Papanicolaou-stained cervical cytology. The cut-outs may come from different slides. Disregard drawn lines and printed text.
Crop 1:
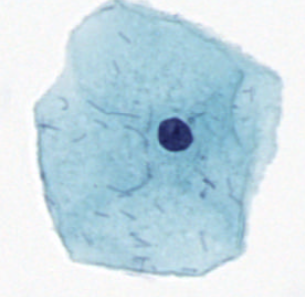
Intermediate squamous cell(s). Category: normal cellular component.
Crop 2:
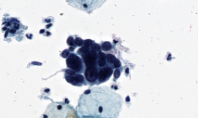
Interpretation: adenocarcinoma, NOS.
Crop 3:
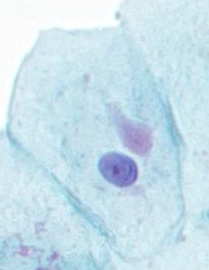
This shows intermediate squamous cell(s).
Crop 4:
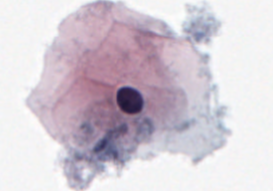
Superficial squamous cell(s).
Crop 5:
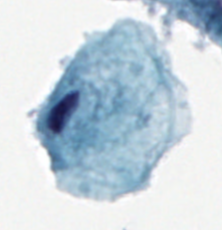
Seen here: intermediate squamous cell(s) (category: normal cellular component).